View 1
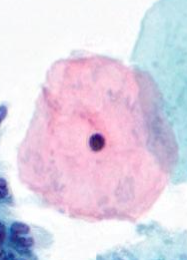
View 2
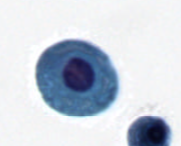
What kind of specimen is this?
Papanicolaou-stained cervical cytology.
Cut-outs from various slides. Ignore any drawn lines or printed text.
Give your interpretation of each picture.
View 1: superficial squamous cell(s)
View 2: parabasal cell(s)